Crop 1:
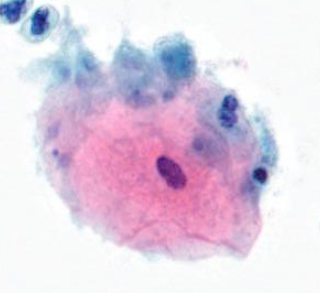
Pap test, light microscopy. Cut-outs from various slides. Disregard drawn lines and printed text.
This shows Trichomonas vaginalis.
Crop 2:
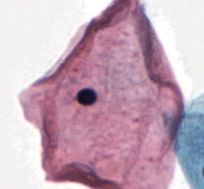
Read as superficial squamous cell(s).
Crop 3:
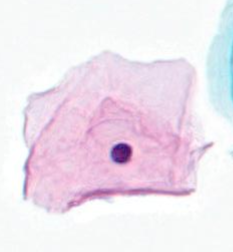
The finding here is superficial squamous cell(s).
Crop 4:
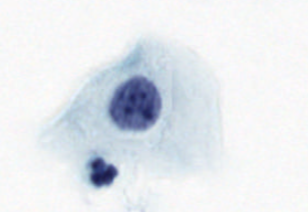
The finding here is intermediate squamous cell(s).
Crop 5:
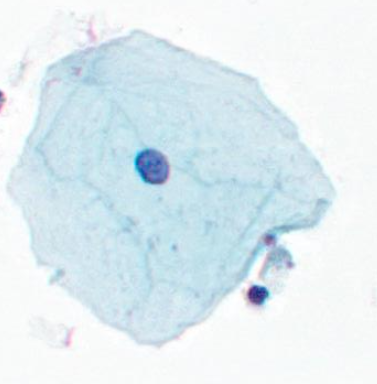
The finding here is intermediate squamous cell(s).